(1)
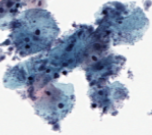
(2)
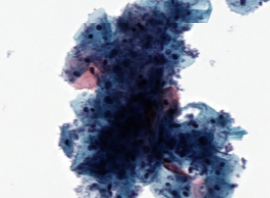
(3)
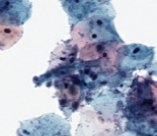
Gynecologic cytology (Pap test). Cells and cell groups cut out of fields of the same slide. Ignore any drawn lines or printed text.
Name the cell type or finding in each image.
Image 1: shift in flora suggestive of bacterial vaginosis
Image 2: shift in flora suggestive of bacterial vaginosis
Image 3: shift in flora suggestive of bacterial vaginosis